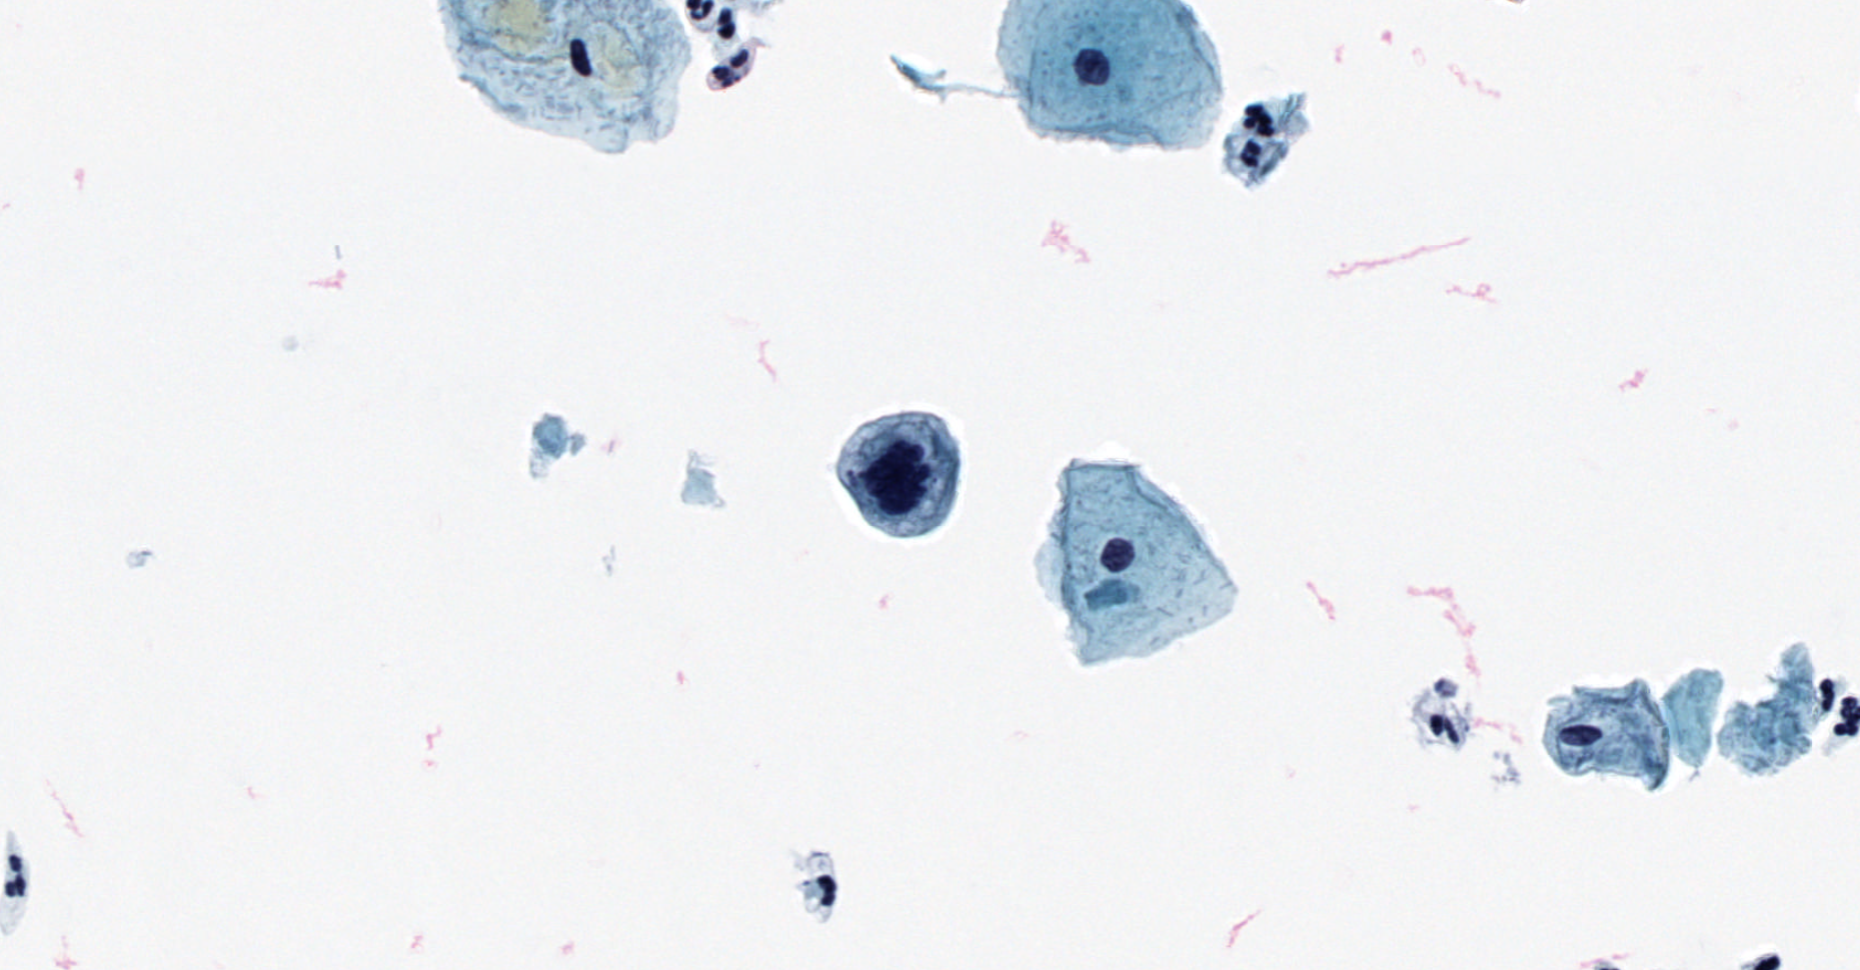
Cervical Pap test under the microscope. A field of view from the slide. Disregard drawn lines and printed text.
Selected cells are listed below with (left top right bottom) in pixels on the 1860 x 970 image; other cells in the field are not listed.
- (736 351 1038 593): ASC-H